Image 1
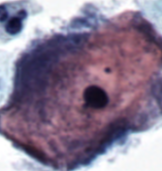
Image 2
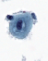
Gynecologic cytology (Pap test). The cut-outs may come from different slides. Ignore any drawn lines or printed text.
Image 1: superficial squamous cell(s)
Image 2: parabasal cell(s)